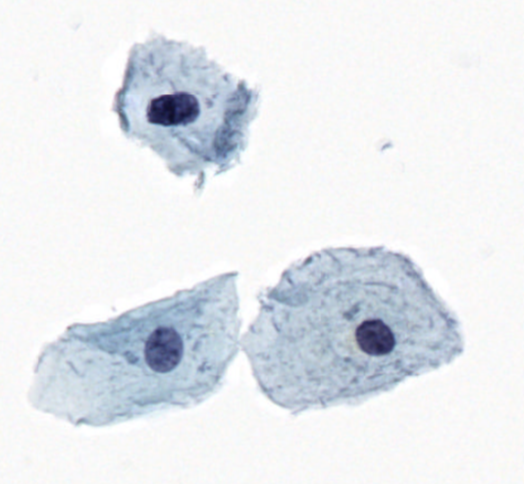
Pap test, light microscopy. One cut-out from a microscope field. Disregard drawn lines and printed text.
Intermediate squamous cell(s). Category: normal cellular component.